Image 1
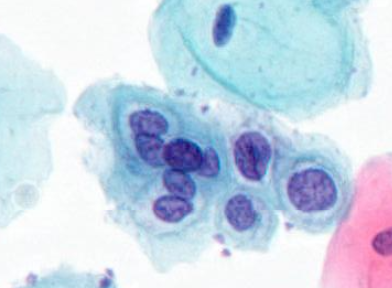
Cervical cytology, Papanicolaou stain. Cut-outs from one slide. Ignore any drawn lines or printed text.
Atypical squamous cells, cannot exclude HSIL (ASC-H).
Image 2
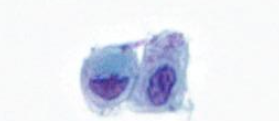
This shows low-grade squamous intraepithelial lesion (LSIL).
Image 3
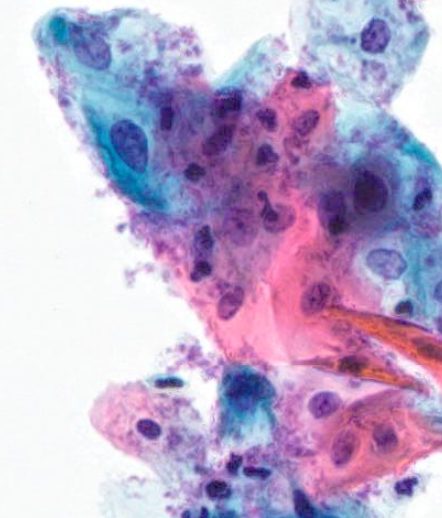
This shows keratotic change.
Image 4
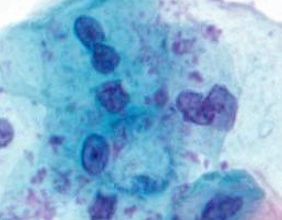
Gardnerella vaginalis (shift in flora suggestive of bacterial vaginosis). Category: organism.